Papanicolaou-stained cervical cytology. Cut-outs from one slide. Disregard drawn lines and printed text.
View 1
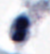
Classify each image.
The finding here is polymorphonuclear neutrophil(s).
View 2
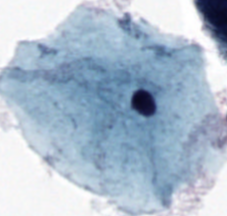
This shows superficial squamous cell(s).
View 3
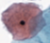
Superficial squamous cell(s). Category: normal cellular component.
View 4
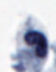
Polymorphonuclear neutrophil(s).
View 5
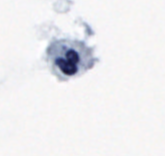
Interpretation: polymorphonuclear neutrophil(s).
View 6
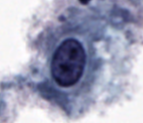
Parabasal cell(s).